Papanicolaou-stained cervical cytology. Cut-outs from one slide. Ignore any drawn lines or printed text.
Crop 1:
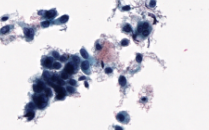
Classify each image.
Read as squamous cell carcinoma (SCC).
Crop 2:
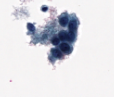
High-grade squamous intraepithelial lesion (HSIL).
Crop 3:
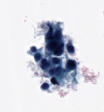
ASC-H. Category: epithelial cell abnormality, squamous.
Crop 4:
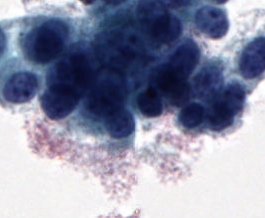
Read as squamous cell carcinoma (SCC).
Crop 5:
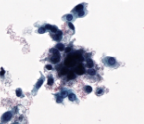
Interpretation: squamous cell carcinoma (SCC).